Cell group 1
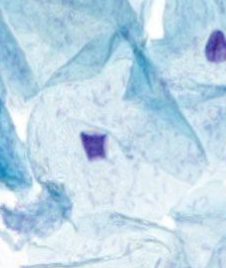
Gynecologic cytology (Pap test).
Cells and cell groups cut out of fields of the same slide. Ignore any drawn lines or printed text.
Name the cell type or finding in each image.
Interpretation: ASC-US.
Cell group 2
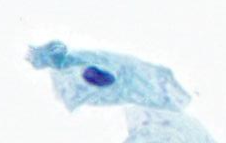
Seen here: ASC-US (category: epithelial cell abnormality, squamous).
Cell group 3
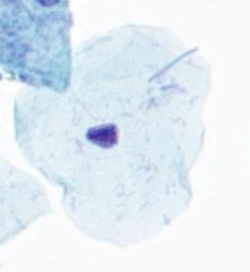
The finding here is ASC-US.
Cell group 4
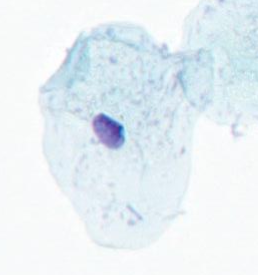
Read as ASC-US.
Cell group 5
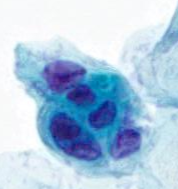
Low-grade squamous intraepithelial lesion (LSIL).
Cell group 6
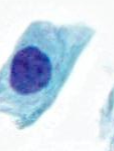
Interpretation: low-grade squamous intraepithelial lesion (LSIL).